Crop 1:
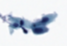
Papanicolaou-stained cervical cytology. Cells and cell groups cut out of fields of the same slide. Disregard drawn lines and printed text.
The finding here is squamous metaplasia.
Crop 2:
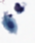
Read as squamous metaplasia.
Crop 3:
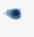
Squamous metaplasia. Category: non-neoplastic finding.
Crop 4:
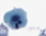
The finding here is squamous metaplasia.